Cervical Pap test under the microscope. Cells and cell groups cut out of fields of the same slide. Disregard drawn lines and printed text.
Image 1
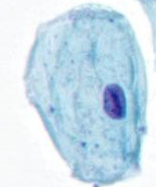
{"finding": "intermediate squamous cell(s)", "category": "normal cellular component"}
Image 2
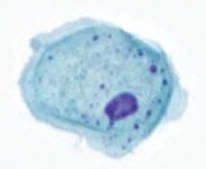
{"finding": "intermediate squamous cell(s)", "category": "normal cellular component"}
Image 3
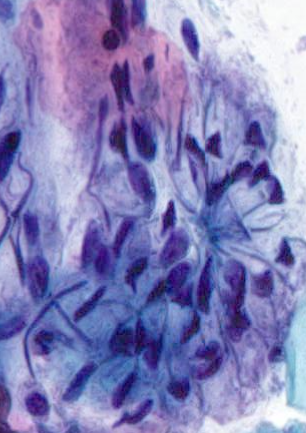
{"finding": "endocervical cell(s)", "category": "normal cellular component"}
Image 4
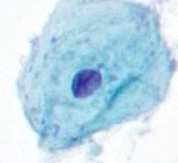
{"finding": "intermediate squamous cell(s)", "category": "normal cellular component"}
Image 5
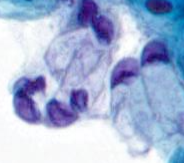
{"finding": "endocervical cell(s)", "category": "normal cellular component"}